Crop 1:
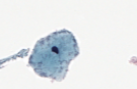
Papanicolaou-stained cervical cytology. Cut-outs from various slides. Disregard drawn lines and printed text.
Finding: superficial squamous cell(s)
Category: normal cellular component
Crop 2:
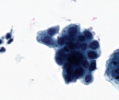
Finding: high-grade squamous intraepithelial lesion (HSIL)
Category: epithelial cell abnormality, squamous
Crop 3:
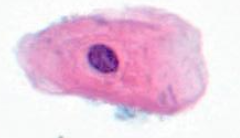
Finding: intermediate squamous cell(s)
Category: normal cellular component
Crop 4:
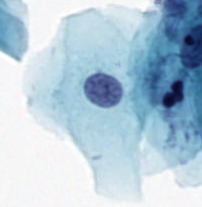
Finding: intermediate squamous cell(s)
Category: normal cellular component